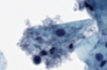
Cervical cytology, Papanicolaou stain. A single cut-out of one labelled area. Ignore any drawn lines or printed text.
Finding: Gardnerella vaginalis
Category: organism